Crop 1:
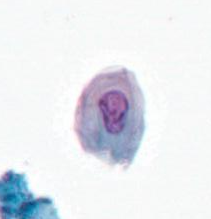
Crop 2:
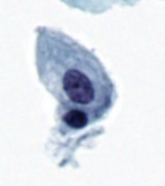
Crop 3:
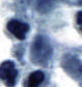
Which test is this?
Cervical cytology, Papanicolaou stain.
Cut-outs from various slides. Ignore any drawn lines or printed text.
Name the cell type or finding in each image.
Crop 1: squamous metaplasia
Crop 2: ASC-US
Crop 3: Trichomonas vaginalis